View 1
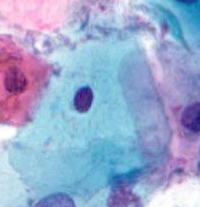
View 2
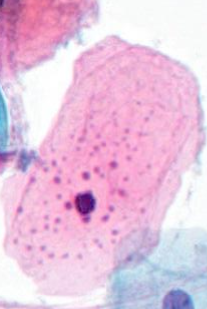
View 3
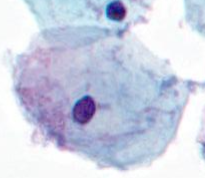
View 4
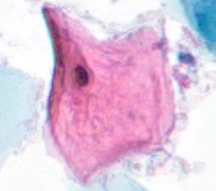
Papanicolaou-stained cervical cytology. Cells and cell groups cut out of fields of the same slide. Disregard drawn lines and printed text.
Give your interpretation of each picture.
View 1: superficial squamous cell(s)
View 2: superficial squamous cell(s)
View 3: superficial squamous cell(s)
View 4: superficial squamous cell(s)